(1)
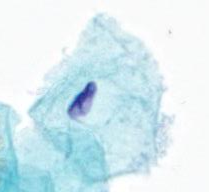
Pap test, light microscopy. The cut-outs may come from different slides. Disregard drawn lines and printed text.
This shows intermediate squamous cell(s).
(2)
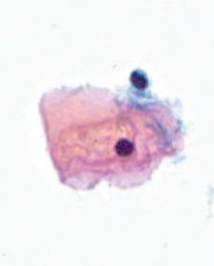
Seen here: superficial squamous cell(s) (category: normal cellular component).
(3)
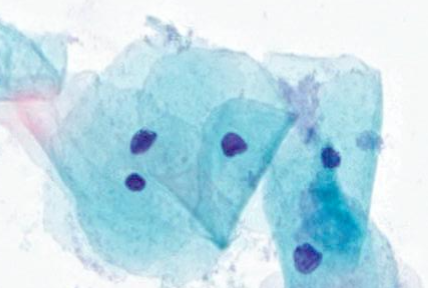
Read as intermediate squamous cell(s).
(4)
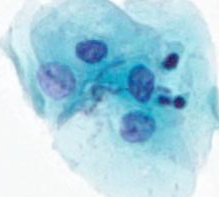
Interpretation: intermediate squamous cell(s).
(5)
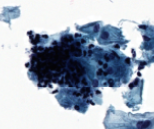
Interpretation: polymorphonuclear neutrophil(s).
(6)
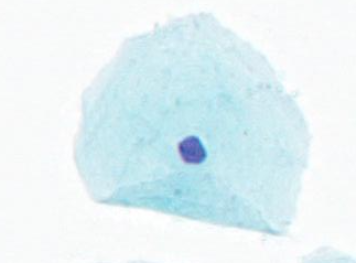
Intermediate squamous cell(s). Category: normal cellular component.
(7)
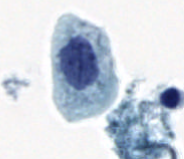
Parabasal cell(s). Category: normal cellular component.
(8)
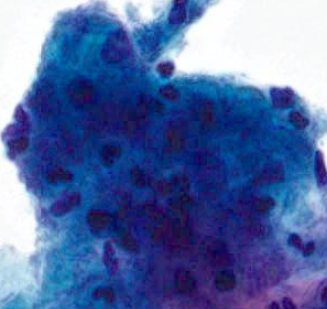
Interpretation: Gardnerella vaginalis (shift in flora suggestive of bacterial vaginosis).